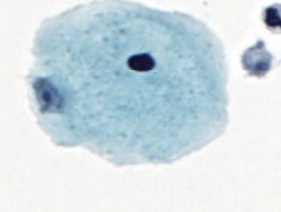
Pap test, light microscopy.
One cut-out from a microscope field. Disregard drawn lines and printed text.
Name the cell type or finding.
Superficial squamous cell(s). Category: normal cellular component.